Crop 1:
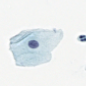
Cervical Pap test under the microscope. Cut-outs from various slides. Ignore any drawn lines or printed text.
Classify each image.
Read as intermediate squamous cell(s).
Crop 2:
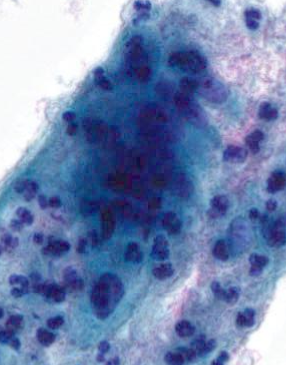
The finding here is atypical squamous cells of undetermined significance (ASC-US).
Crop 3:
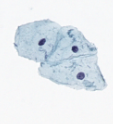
Interpretation: superficial squamous cell(s).
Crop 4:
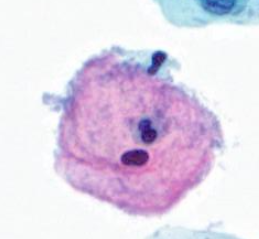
The finding here is superficial squamous cell(s).
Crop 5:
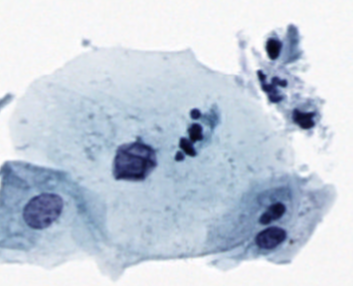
Intermediate squamous cell(s). Category: normal cellular component.